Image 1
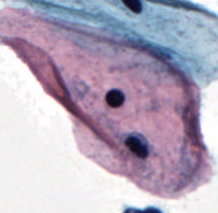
Papanicolaou-stained cervical cytology.
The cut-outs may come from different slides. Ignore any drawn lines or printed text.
{"finding": "superficial squamous cell(s)", "category": "normal cellular component"}
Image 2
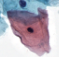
{"finding": "superficial squamous cell(s)", "category": "normal cellular component"}
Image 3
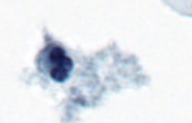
{"finding": "neutrophil(s)"}
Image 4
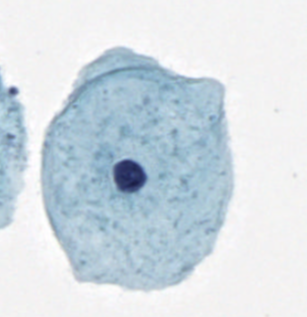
{"finding": "intermediate squamous cell(s)", "category": "normal cellular component"}